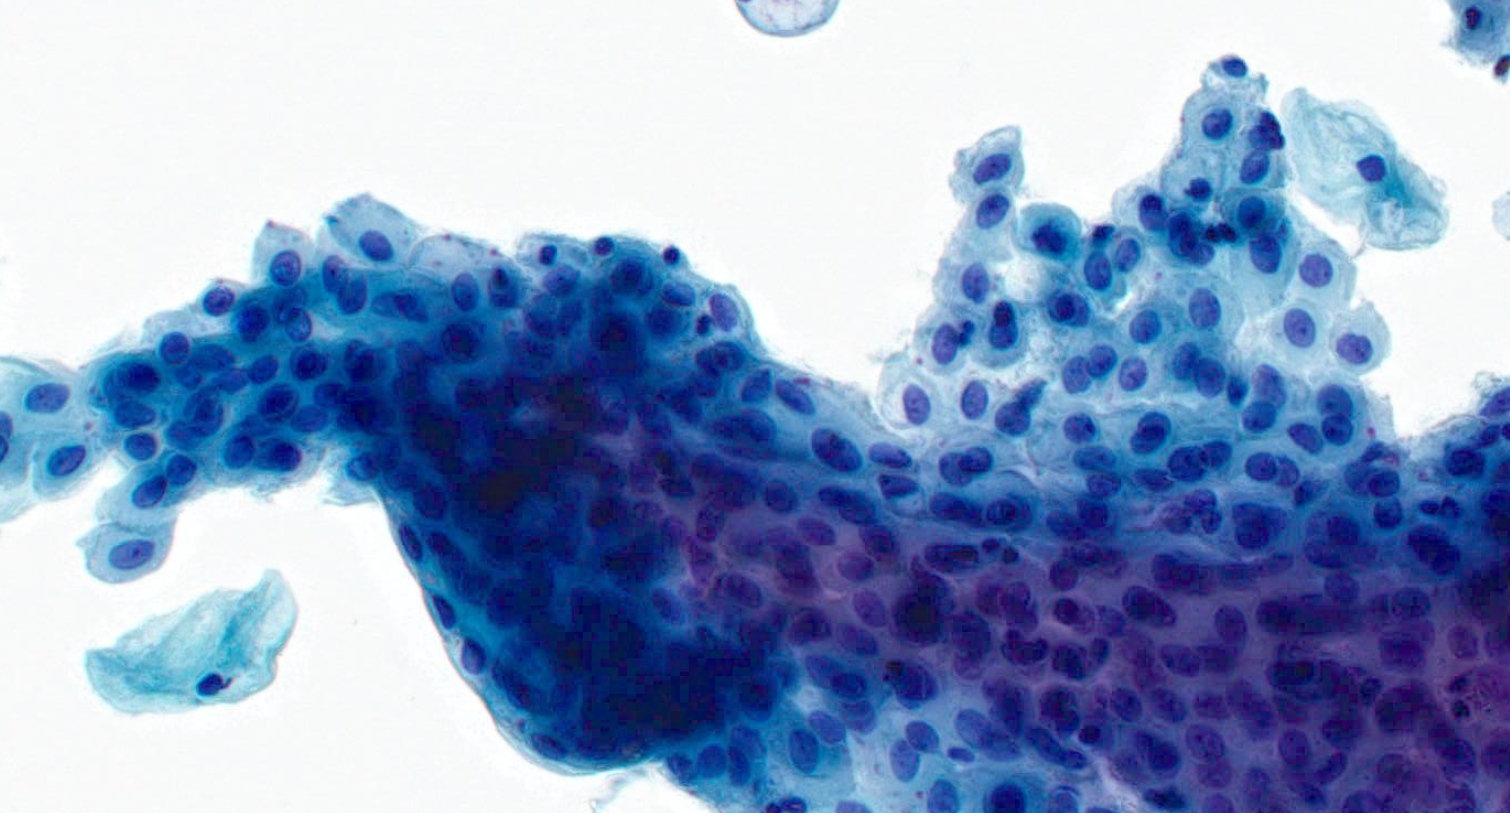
Cervical cytology, Papanicolaou stain.
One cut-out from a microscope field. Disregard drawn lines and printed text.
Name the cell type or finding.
Interpretation: squamous metaplasia.